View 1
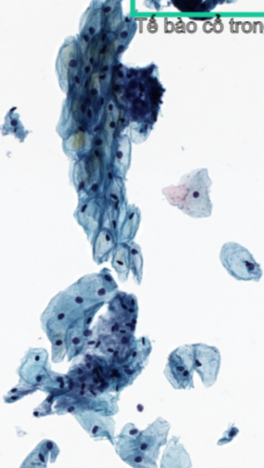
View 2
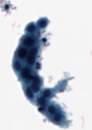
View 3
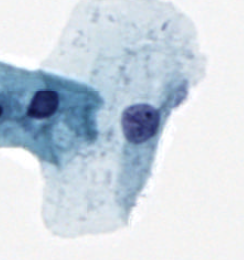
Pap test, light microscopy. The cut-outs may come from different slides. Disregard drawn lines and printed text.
View 1: squamous cell(s) with repair
View 2: squamous metaplasia
View 3: intermediate squamous cell(s)